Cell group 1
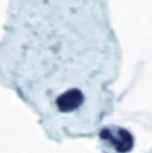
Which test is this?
Pap test, light microscopy.
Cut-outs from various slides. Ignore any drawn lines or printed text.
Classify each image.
Interpretation: superficial squamous cell(s).
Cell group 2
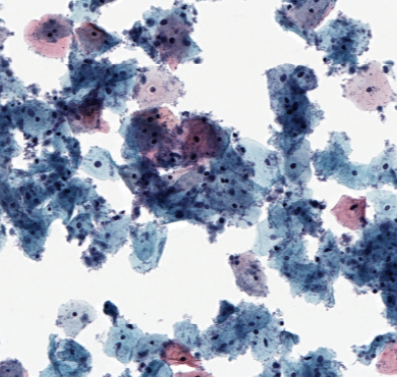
Interpretation: Gardnerella vaginalis.
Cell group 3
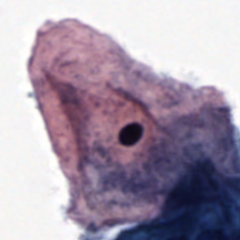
Superficial squamous cell(s). Category: normal cellular component.